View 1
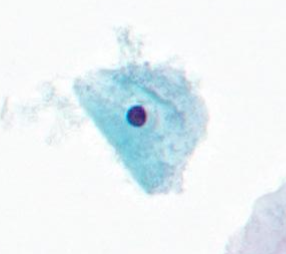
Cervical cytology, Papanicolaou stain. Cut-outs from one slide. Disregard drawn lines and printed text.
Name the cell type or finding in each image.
Seen here: superficial squamous cell(s) (category: normal cellular component).
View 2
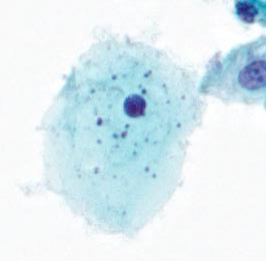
Superficial squamous cell(s). Category: normal cellular component.
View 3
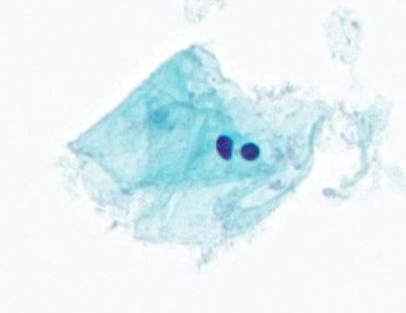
Interpretation: superficial squamous cell(s).
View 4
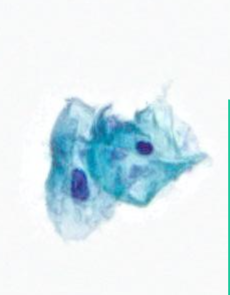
This shows shift in flora suggestive of bacterial vaginosis.
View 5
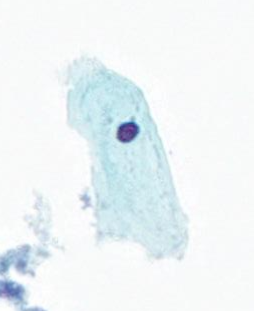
Read as superficial squamous cell(s).
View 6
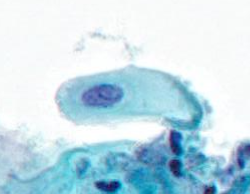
Seen here: squamous metaplasia (category: non-neoplastic finding).